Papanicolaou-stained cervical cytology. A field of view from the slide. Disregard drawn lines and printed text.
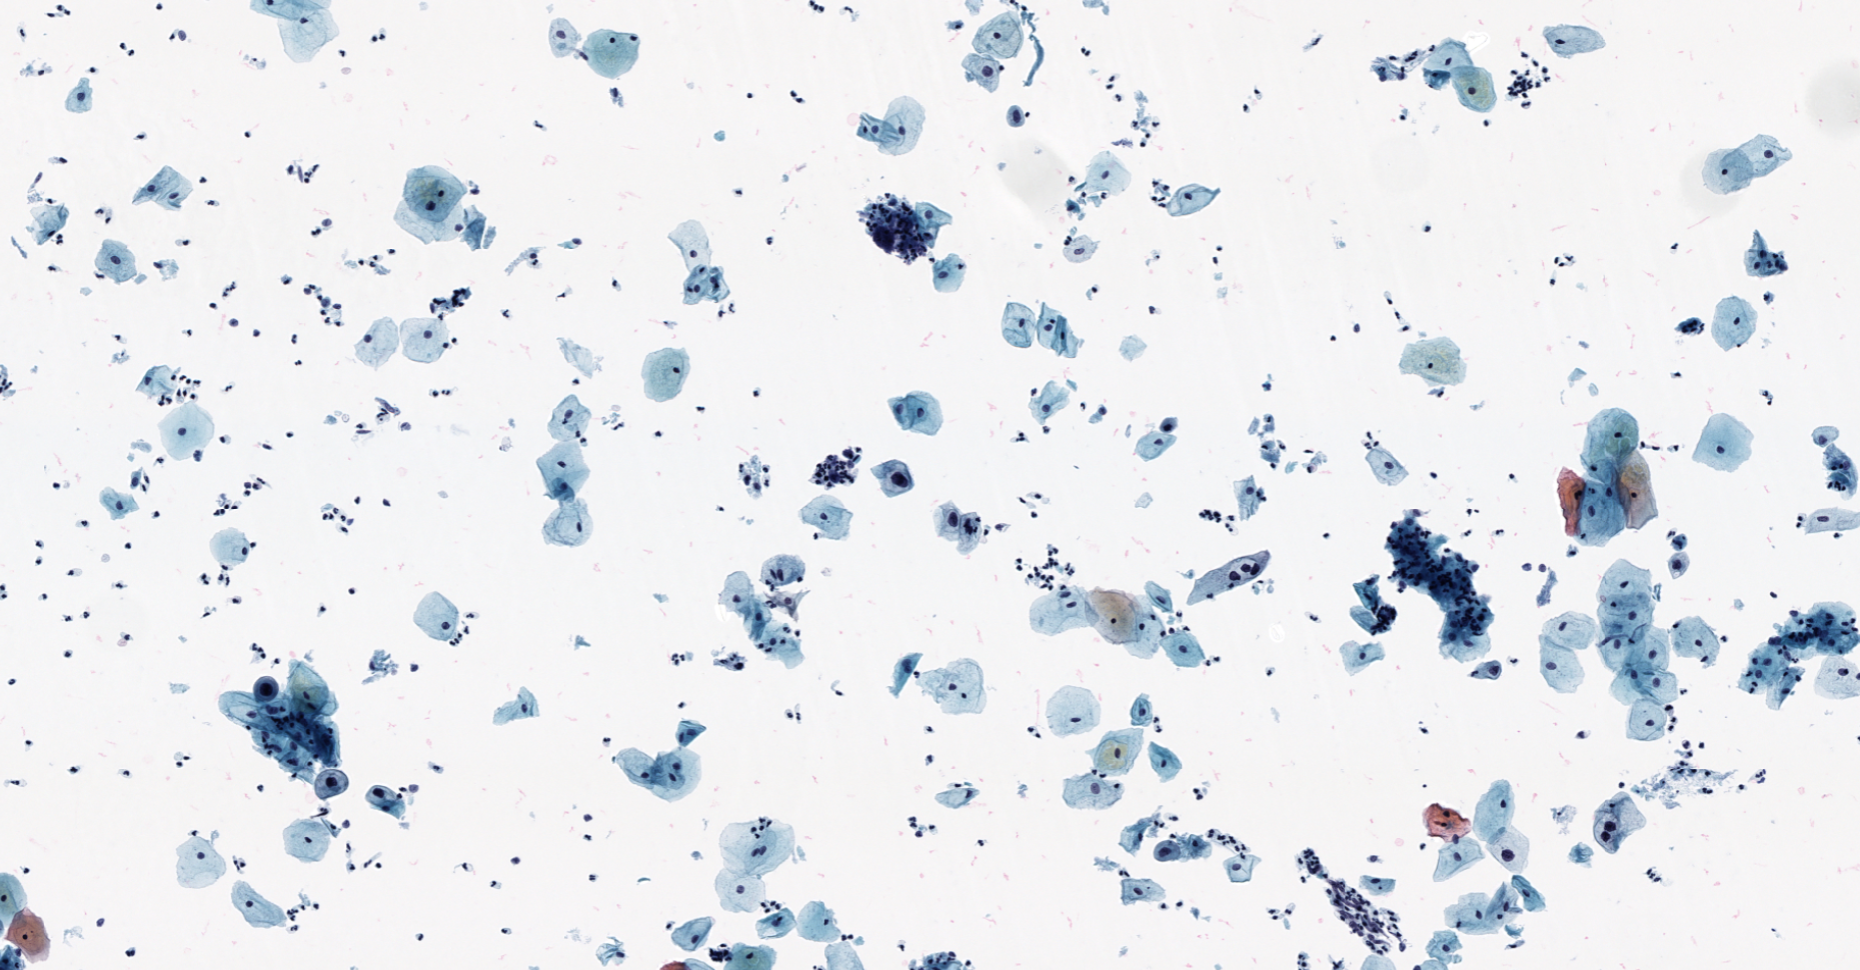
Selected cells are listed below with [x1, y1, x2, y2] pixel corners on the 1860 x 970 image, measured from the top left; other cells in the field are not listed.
1. Atypical squamous cells, cannot exclude HSIL (ASC-H): [859, 436, 955, 504]
2. Atypical squamous cells, cannot exclude HSIL (ASC-H): [931, 501, 1008, 555]
3. Squamous metaplasia: [986, 84, 1043, 151]
4. Atypical squamous cells, cannot exclude HSIL (ASC-H): [1169, 543, 1311, 638]